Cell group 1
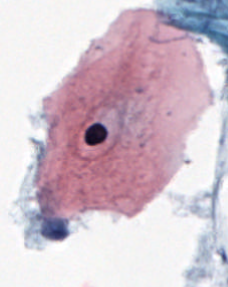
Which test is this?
Cervical cytology, Papanicolaou stain.
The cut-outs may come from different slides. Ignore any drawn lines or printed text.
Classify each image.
The finding here is superficial squamous cell(s).
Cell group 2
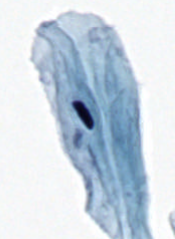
Read as superficial squamous cell(s).
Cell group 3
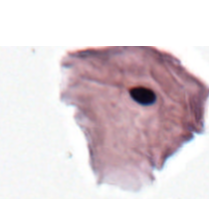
The finding here is superficial squamous cell(s).
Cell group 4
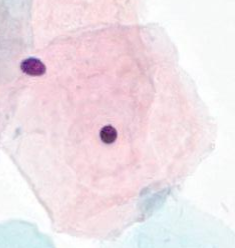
Seen here: superficial squamous cell(s) (category: normal cellular component).